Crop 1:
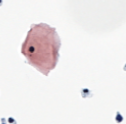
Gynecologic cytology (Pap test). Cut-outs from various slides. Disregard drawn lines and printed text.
{"finding": "superficial squamous cell(s)", "category": "normal cellular component"}
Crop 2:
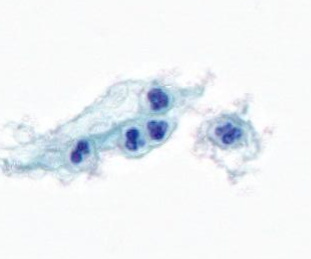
{"finding": "neutrophil(s)"}
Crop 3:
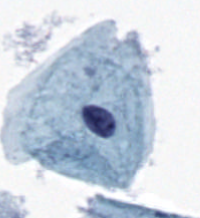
{"finding": "intermediate squamous cell(s)", "category": "normal cellular component"}
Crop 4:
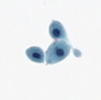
{"finding": "parabasal cell(s)", "category": "normal cellular component"}
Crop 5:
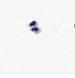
{"finding": "neutrophil(s)"}
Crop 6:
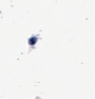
{"finding": "neutrophil(s)"}
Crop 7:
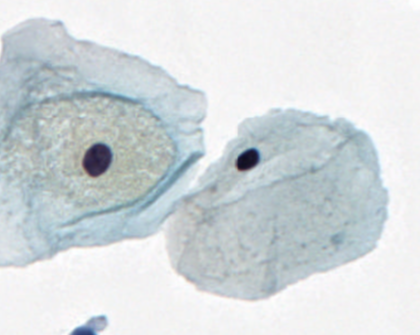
{"finding": "superficial squamous cell(s)", "category": "normal cellular component"}
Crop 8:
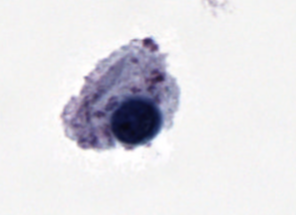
{"finding": "ASC-H", "category": "epithelial cell abnormality, squamous"}